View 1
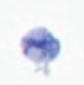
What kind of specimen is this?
Cervical cytology, Papanicolaou stain.
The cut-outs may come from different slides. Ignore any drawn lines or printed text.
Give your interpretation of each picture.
The finding here is lymphocyte(s).
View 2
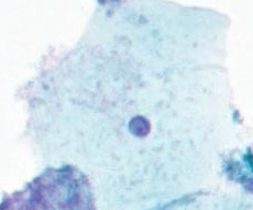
Seen here: Gardnerella vaginalis (shift in flora suggestive of bacterial vaginosis) (category: organism).
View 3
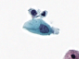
Seen here: squamous metaplasia (category: non-neoplastic finding).
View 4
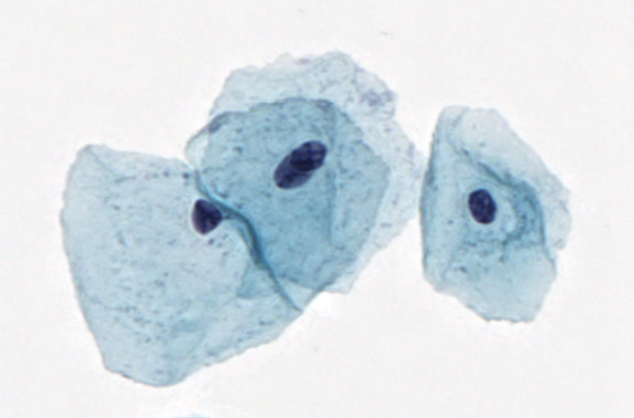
Interpretation: intermediate squamous cell(s).
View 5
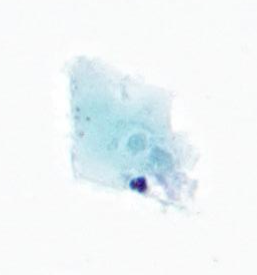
Seen here: superficial squamous cell(s) (category: normal cellular component).
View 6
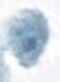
This shows Trichomonas vaginalis.